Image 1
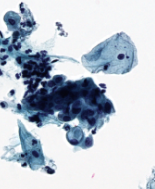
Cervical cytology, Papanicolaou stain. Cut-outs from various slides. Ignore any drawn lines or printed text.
The finding here is squamous metaplasia.
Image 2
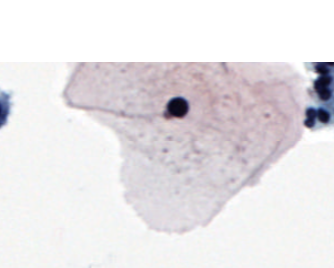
Seen here: superficial squamous cell(s) (category: normal cellular component).
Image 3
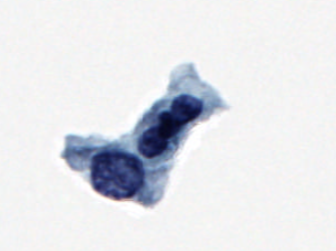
Seen here: high-grade squamous intraepithelial lesion (HSIL) (category: epithelial cell abnormality, squamous).
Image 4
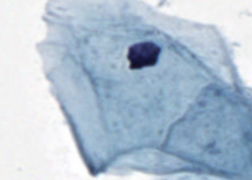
Seen here: superficial squamous cell(s) (category: normal cellular component).
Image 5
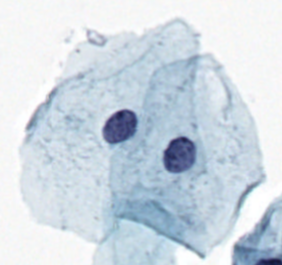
Interpretation: intermediate squamous cell(s).
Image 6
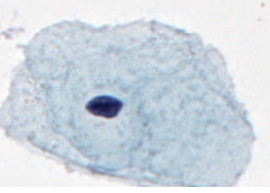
This shows intermediate squamous cell(s).
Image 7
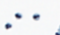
The finding here is polymorphonuclear neutrophil(s).
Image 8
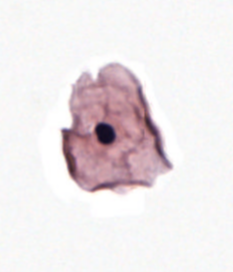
Read as superficial squamous cell(s).